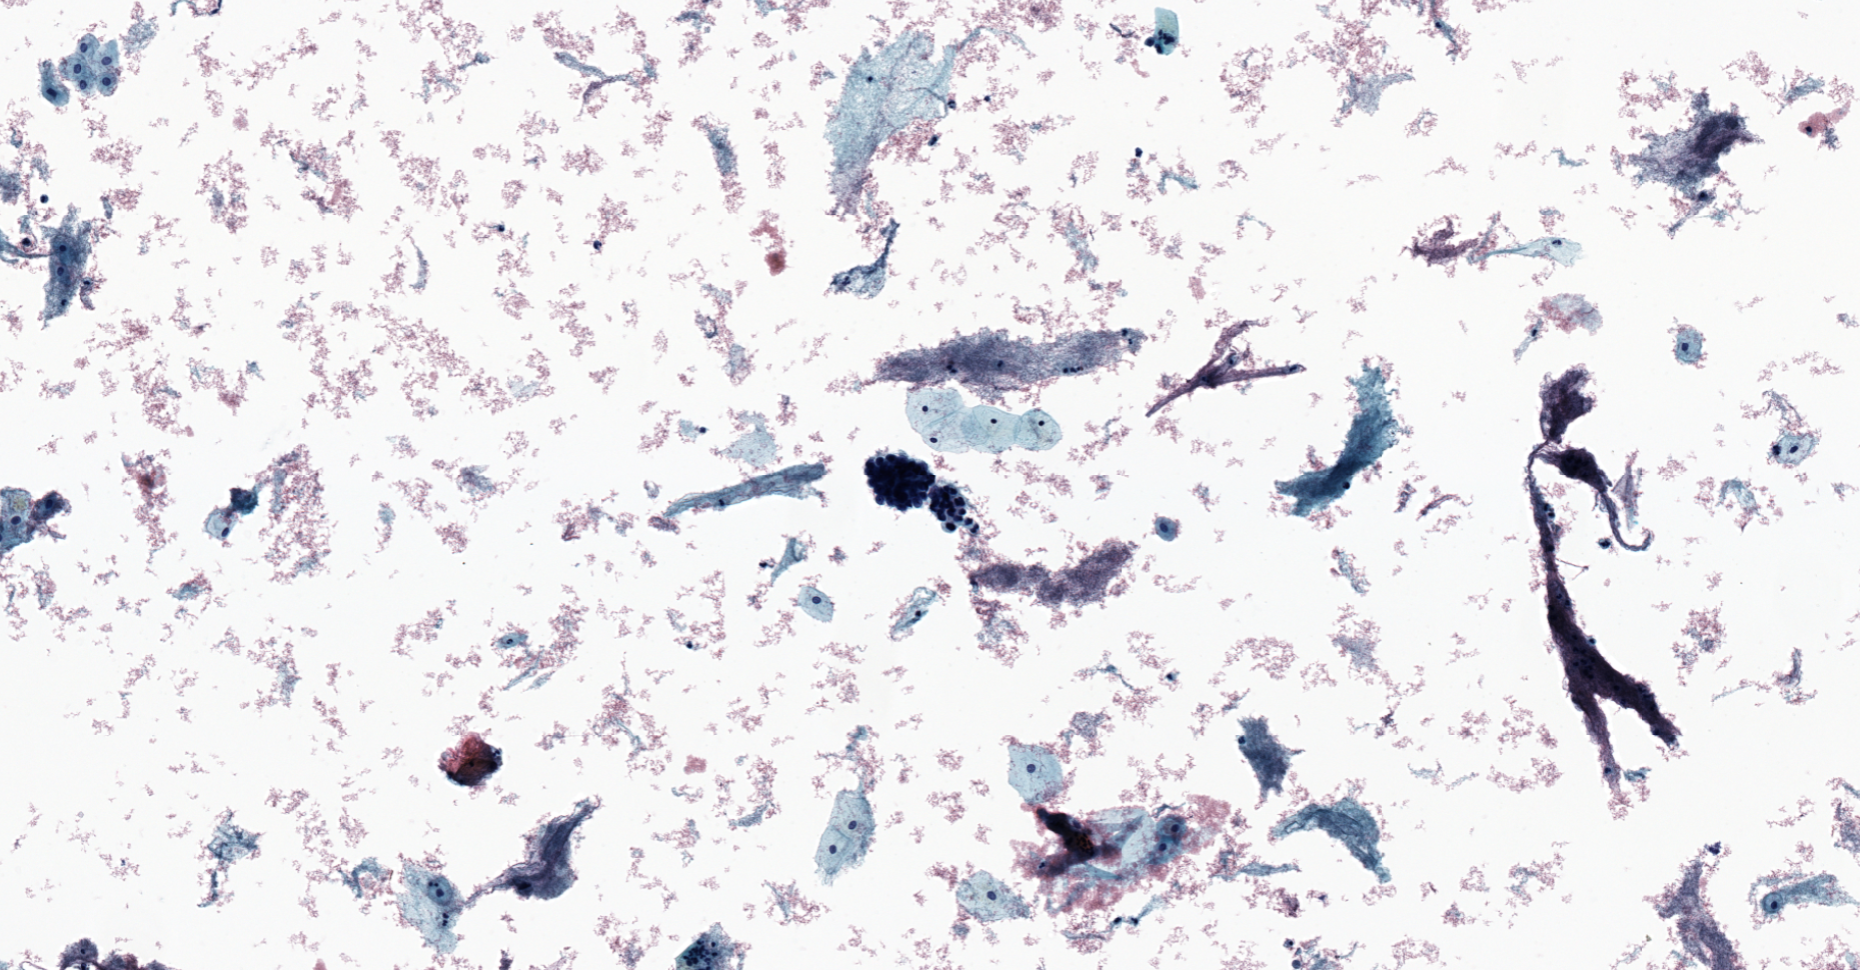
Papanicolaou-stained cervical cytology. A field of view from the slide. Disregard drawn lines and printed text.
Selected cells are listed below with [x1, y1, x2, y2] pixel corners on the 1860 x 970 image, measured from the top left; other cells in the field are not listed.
- [36, 20, 157, 113]: squamous metaplasia
- [833, 426, 1016, 580]: endocervical adenocarcinoma